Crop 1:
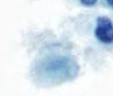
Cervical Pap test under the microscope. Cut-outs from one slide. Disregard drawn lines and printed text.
Finding: Trichomonas vaginalis
Category: organism
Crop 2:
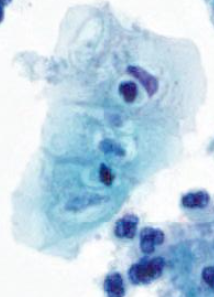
Finding: superficial squamous cell(s)
Category: normal cellular component
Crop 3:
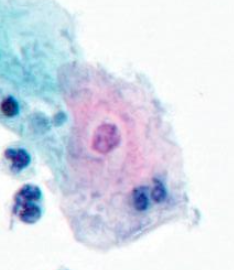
Finding: superficial squamous cell(s)
Category: normal cellular component
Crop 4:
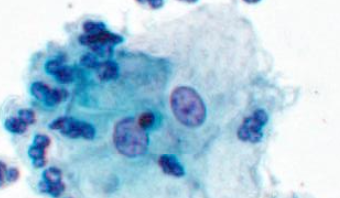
Finding: squamous cell(s) with repair
Category: non-neoplastic finding
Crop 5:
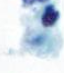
Finding: Trichomonas vaginalis
Category: organism
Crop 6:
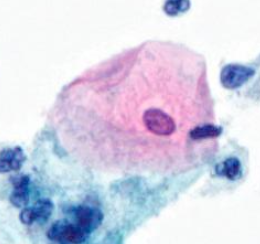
Finding: superficial squamous cell(s)
Category: normal cellular component
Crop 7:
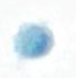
Finding: Trichomonas vaginalis
Category: organism
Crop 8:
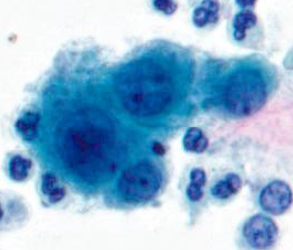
Finding: squamous metaplasia
Category: non-neoplastic finding